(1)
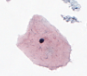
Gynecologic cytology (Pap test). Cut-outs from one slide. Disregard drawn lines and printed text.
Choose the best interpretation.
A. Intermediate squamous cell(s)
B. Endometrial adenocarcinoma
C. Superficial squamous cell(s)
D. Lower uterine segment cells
C. Superficial squamous cell(s)
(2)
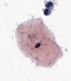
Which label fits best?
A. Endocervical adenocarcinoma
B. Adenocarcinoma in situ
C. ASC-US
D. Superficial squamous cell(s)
D. Superficial squamous cell(s)